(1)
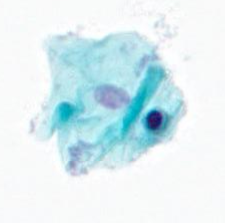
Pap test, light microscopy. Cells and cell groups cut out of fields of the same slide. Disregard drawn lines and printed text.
Finding: superficial squamous cell(s)
Category: normal cellular component
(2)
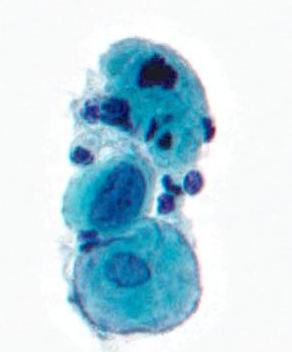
Finding: atypical squamous cells, cannot exclude HSIL (ASC-H)
Category: epithelial cell abnormality, squamous
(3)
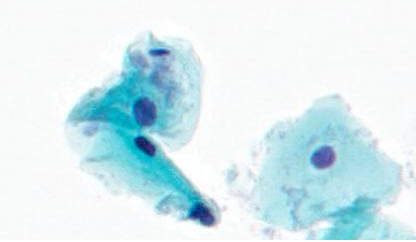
Finding: intermediate squamous cell(s)
Category: normal cellular component
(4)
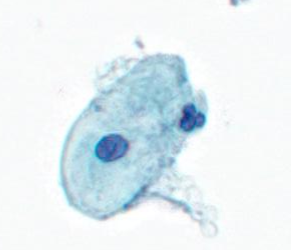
Finding: intermediate squamous cell(s)
Category: normal cellular component
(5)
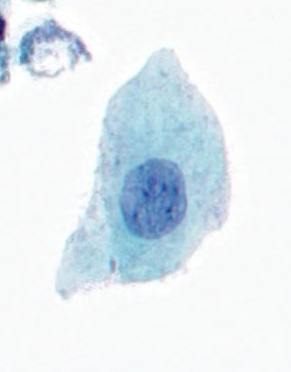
Finding: ASC-US
Category: epithelial cell abnormality, squamous
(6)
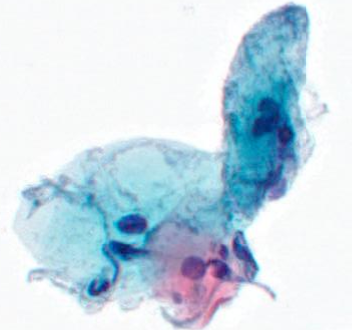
Finding: intermediate squamous cell(s)
Category: normal cellular component